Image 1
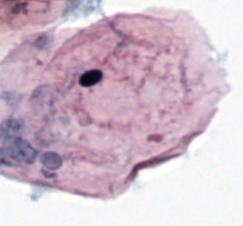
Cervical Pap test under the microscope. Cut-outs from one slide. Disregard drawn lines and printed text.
Finding: superficial squamous cell(s)
Category: normal cellular component
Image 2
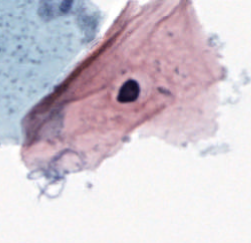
Finding: superficial squamous cell(s)
Category: normal cellular component
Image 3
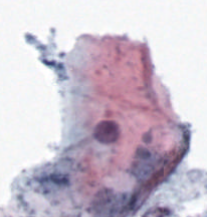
Finding: superficial squamous cell(s)
Category: normal cellular component
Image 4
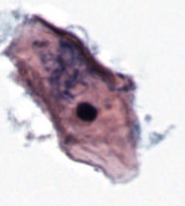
Finding: superficial squamous cell(s)
Category: normal cellular component
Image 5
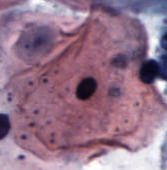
Finding: superficial squamous cell(s)
Category: normal cellular component
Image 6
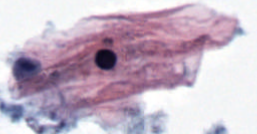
Finding: superficial squamous cell(s)
Category: normal cellular component